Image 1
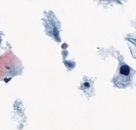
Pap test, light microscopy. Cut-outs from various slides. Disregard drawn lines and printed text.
This shows Trichomonas vaginalis.
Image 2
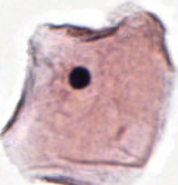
Interpretation: superficial squamous cell(s).